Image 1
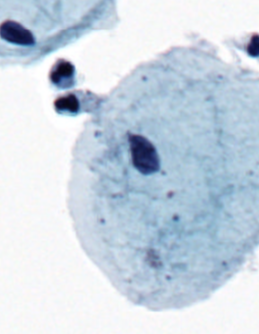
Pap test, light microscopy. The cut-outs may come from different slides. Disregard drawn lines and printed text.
Finding: superficial squamous cell(s)
Category: normal cellular component
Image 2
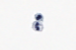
Finding: neutrophil(s)
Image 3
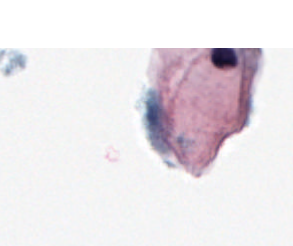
Finding: Trichomonas vaginalis
Category: organism
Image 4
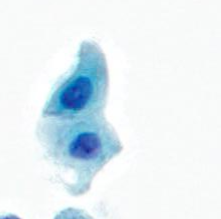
Finding: squamous metaplasia
Category: non-neoplastic finding
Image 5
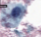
Finding: squamous metaplasia
Category: non-neoplastic finding